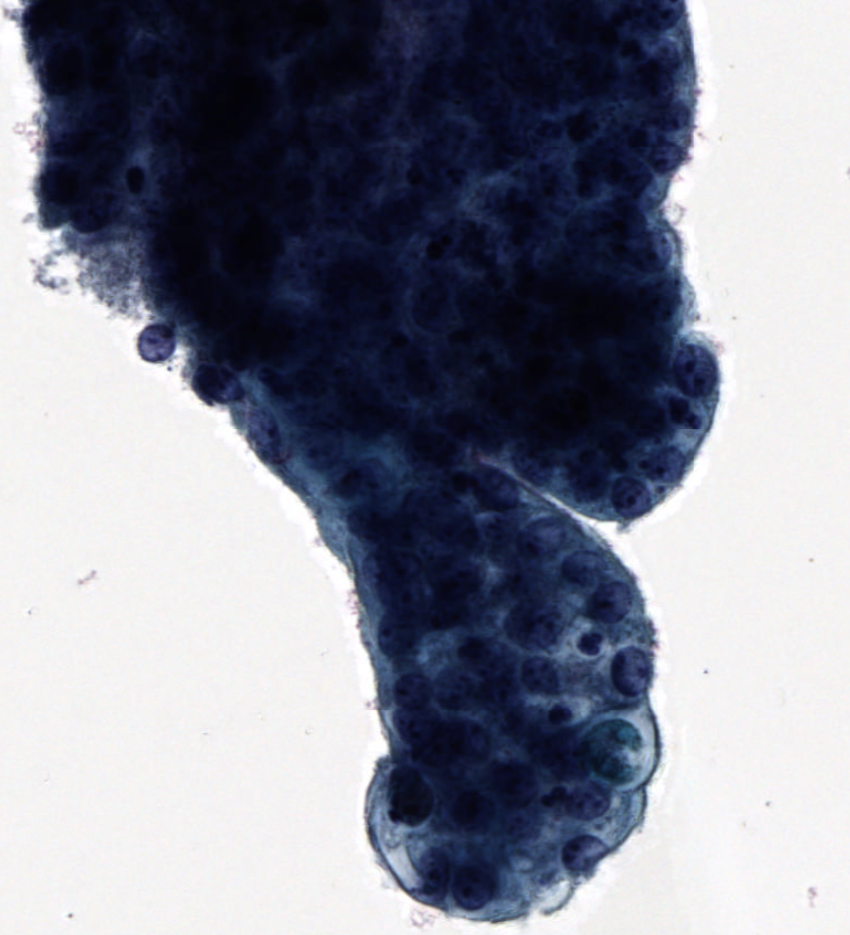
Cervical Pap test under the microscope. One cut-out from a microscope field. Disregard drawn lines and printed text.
{"finding": "endometrial adenocarcinoma", "category": "epithelial cell abnormality, glandular"}